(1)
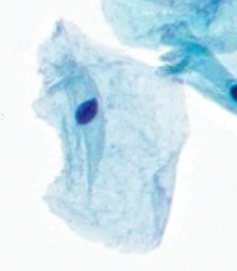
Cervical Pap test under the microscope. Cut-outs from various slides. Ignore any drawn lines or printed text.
Interpretation: intermediate squamous cell(s).
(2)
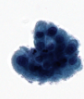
This shows endocervical cells with repair.
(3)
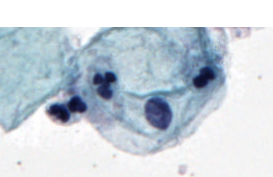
Intermediate squamous cell(s). Category: normal cellular component.
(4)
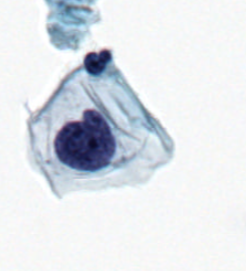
This shows low-grade squamous intraepithelial lesion (LSIL).